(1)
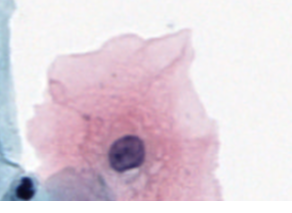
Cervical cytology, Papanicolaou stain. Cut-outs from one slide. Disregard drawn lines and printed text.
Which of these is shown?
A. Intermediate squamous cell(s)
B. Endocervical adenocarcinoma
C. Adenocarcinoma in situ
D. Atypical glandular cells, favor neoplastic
A. Intermediate squamous cell(s)
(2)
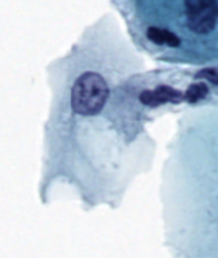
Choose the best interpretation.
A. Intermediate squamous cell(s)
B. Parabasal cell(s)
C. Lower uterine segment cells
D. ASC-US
A. Intermediate squamous cell(s)